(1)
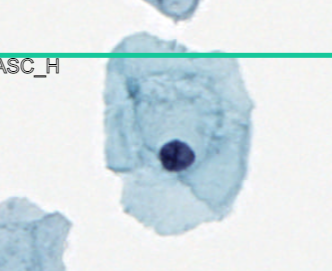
Papanicolaou-stained cervical cytology.
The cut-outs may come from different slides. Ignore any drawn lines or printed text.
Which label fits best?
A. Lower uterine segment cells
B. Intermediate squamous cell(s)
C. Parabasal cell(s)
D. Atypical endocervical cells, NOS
B. Intermediate squamous cell(s)
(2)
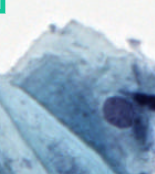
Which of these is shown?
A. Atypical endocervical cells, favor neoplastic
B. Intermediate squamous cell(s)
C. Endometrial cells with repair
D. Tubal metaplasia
B. Intermediate squamous cell(s)
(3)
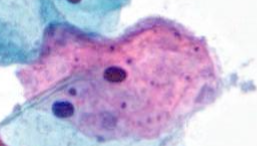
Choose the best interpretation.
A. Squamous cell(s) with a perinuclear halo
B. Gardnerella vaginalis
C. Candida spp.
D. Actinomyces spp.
B. Gardnerella vaginalis